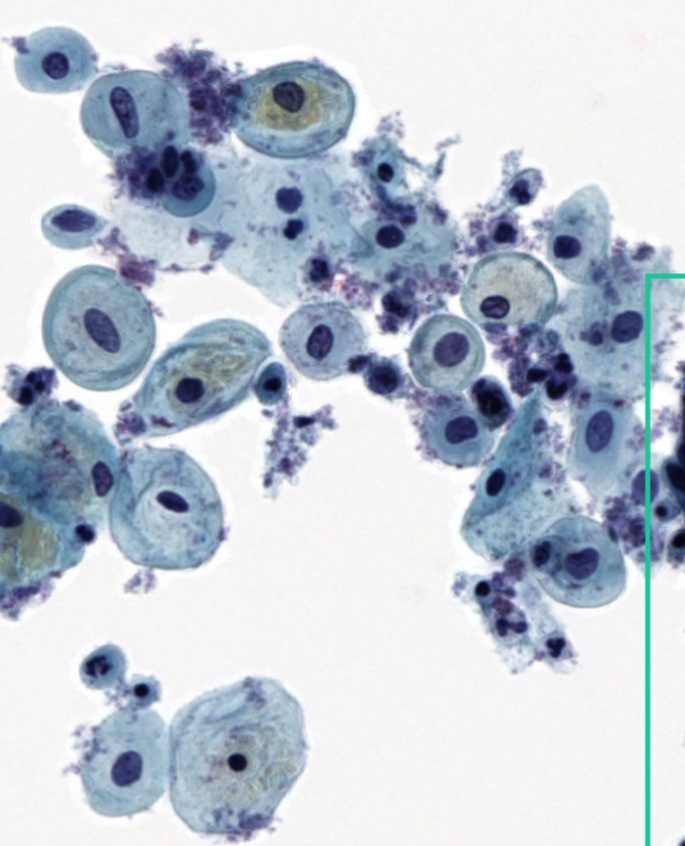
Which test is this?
Cervical Pap test under the microscope.
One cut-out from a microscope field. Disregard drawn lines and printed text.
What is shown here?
Read as parabasal cell(s).